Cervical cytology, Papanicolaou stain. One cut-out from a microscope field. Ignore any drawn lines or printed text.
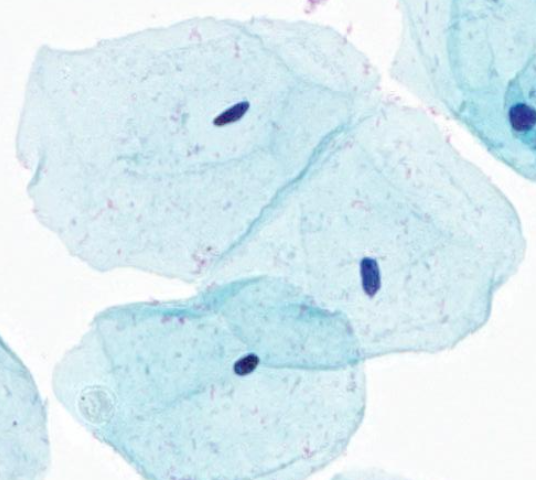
Interpretation: superficial squamous cell(s).